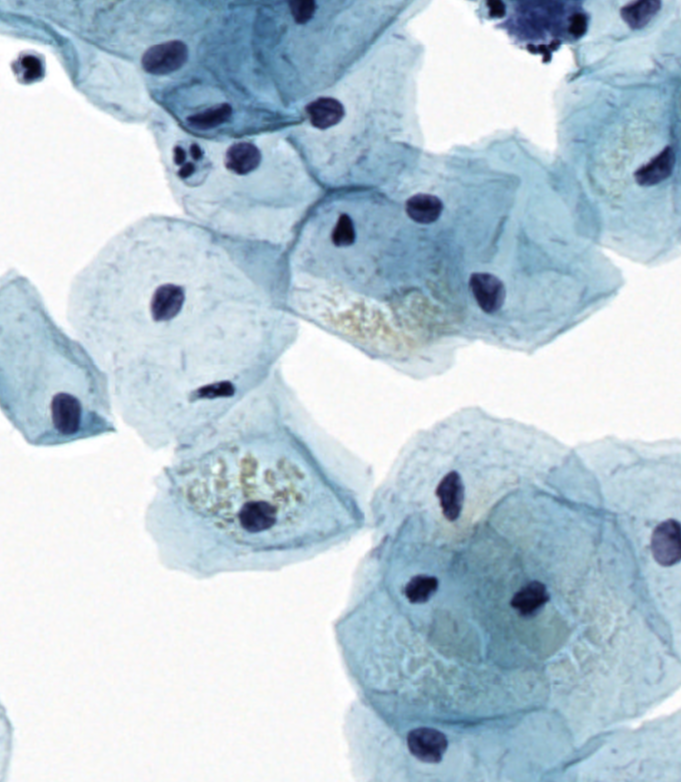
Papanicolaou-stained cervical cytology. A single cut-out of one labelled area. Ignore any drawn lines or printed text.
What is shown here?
Superficial squamous cell(s). Category: normal cellular component.